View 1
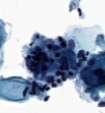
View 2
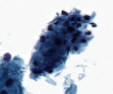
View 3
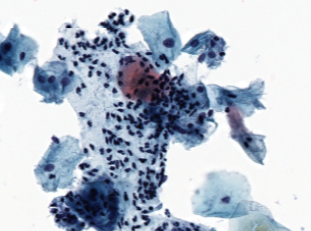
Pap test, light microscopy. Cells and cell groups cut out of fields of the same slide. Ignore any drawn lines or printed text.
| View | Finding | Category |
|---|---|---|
| 1 | neutrophil(s) | - |
| 2 | neutrophil(s) | - |
| 3 | neutrophil(s) | - |